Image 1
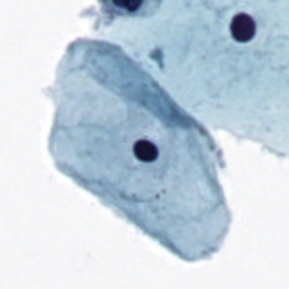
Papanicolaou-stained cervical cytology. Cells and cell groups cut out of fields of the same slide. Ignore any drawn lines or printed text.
Finding: superficial squamous cell(s)
Category: normal cellular component
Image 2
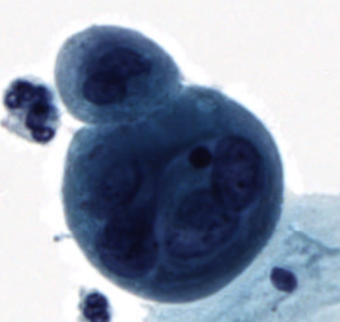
Finding: cellular changes consistent with herpes simplex virus
Category: organism
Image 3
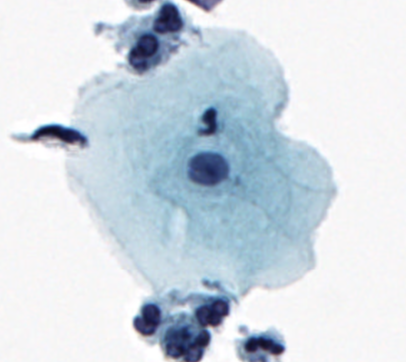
Finding: intermediate squamous cell(s)
Category: normal cellular component
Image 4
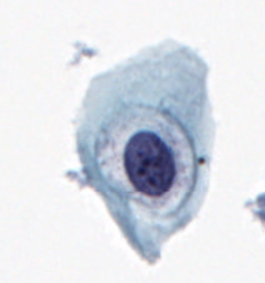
Finding: atypical squamous cells of undetermined significance (ASC-US)
Category: epithelial cell abnormality, squamous
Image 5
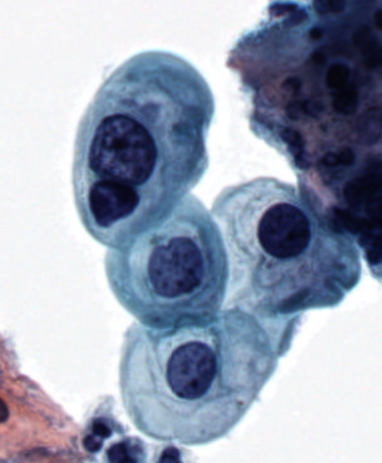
Finding: low-grade squamous intraepithelial lesion (LSIL)
Category: epithelial cell abnormality, squamous